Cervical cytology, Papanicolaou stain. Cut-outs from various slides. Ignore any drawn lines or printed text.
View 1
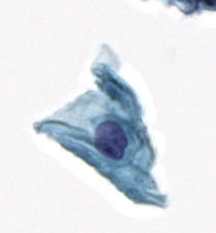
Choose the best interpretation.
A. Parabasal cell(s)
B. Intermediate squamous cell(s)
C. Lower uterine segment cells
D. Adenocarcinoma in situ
B. Intermediate squamous cell(s)
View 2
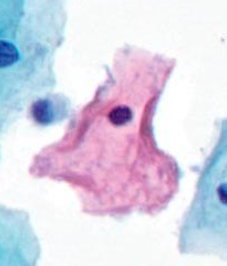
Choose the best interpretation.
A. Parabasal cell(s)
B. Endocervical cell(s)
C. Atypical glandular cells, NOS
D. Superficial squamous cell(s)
D. Superficial squamous cell(s)
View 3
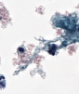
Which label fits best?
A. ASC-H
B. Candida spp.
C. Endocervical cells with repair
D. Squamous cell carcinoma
B. Candida spp.